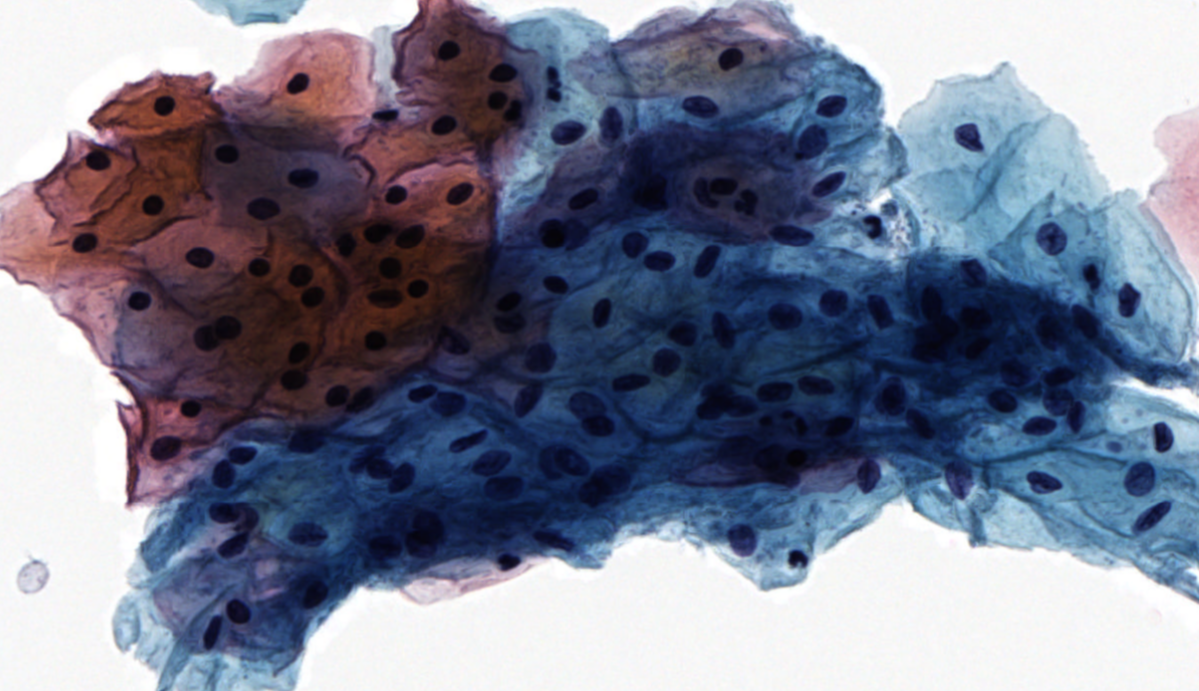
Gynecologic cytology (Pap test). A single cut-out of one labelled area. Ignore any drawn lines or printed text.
Finding: ASC-US
Category: epithelial cell abnormality, squamous